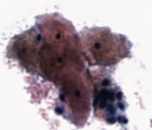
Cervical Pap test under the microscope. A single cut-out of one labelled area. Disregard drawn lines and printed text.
This shows Gardnerella vaginalis.